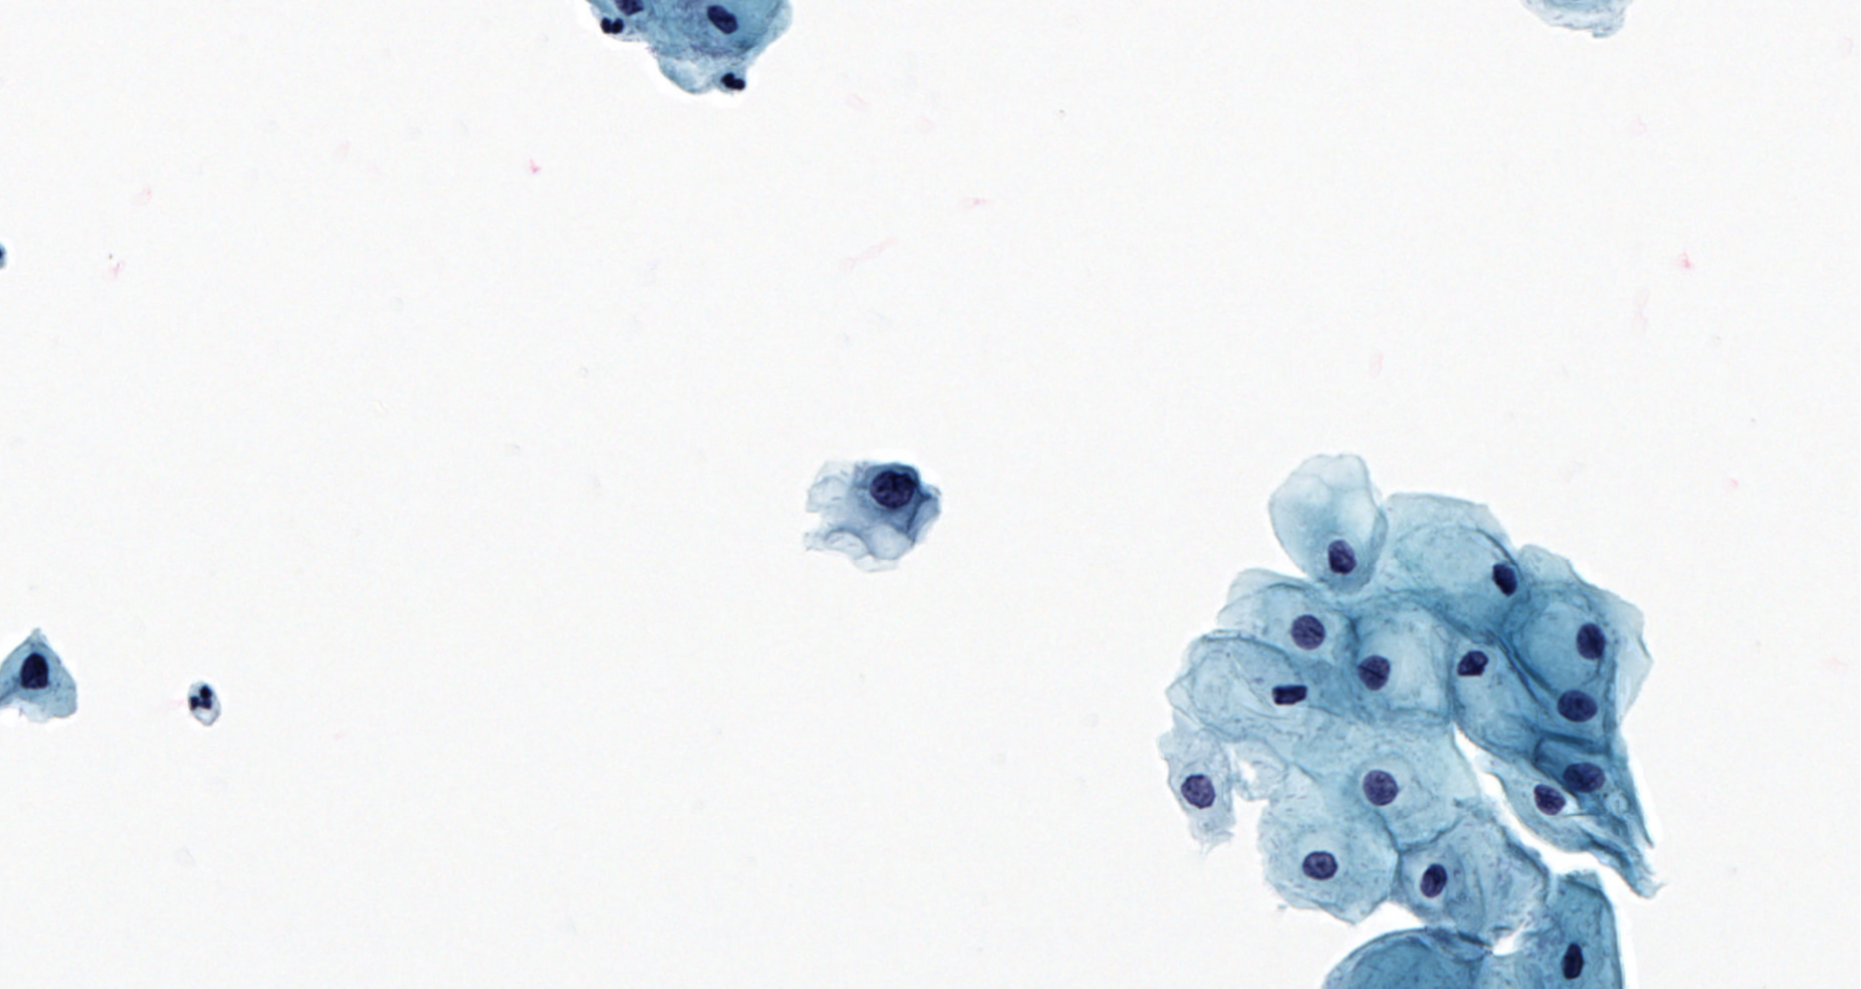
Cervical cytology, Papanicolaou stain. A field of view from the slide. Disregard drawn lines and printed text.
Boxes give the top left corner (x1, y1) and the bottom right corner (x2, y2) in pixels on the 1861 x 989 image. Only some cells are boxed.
Polymorphonuclear neutrophil(s) at x1=175, y1=677, x2=254, y2=741
Polymorphonuclear neutrophil(s) at x1=695, y1=60, x2=805, y2=122
Intermediate squamous cell(s) at x1=1085, y1=382, x2=1693, y2=989